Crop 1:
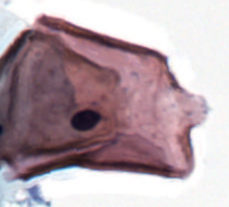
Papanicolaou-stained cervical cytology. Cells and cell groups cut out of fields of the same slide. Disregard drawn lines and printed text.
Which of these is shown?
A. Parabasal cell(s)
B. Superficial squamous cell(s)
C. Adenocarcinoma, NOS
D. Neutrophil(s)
B. Superficial squamous cell(s)
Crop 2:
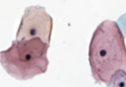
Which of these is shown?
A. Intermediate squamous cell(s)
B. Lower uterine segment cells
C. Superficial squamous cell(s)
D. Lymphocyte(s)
C. Superficial squamous cell(s)